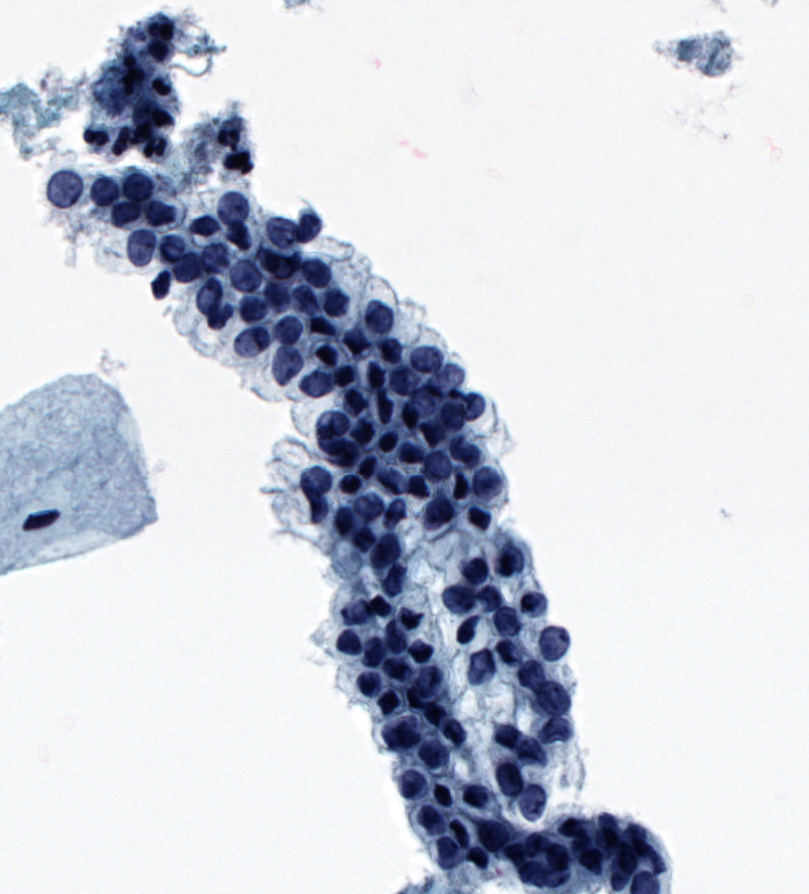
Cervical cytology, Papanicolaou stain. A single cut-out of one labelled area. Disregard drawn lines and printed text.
{"finding": "endocervical cell(s)", "category": "normal cellular component"}